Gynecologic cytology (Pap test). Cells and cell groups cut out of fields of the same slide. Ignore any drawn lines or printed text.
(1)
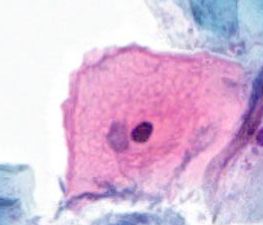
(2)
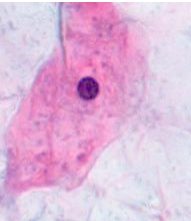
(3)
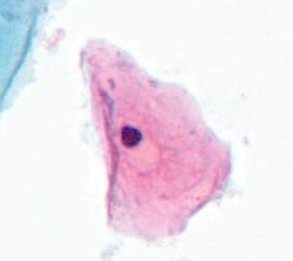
{"image_1": "superficial squamous cell(s)", "image_2": "superficial squamous cell(s)", "image_3": "superficial squamous cell(s)"}